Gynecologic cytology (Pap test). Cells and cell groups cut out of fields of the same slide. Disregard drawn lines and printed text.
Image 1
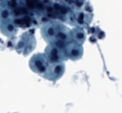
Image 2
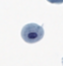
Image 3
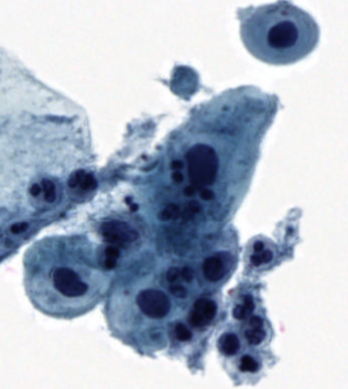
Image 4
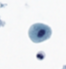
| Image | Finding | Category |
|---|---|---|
| 1 | squamous metaplasia | non-neoplastic finding |
| 2 | squamous metaplasia | non-neoplastic finding |
| 3 | squamous metaplasia | non-neoplastic finding |
| 4 | squamous metaplasia | non-neoplastic finding |